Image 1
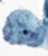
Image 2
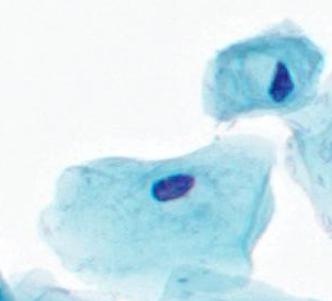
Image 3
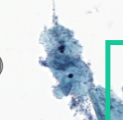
Cervical cytology, Papanicolaou stain.
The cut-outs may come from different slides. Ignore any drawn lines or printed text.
{"image_1": "Gardnerella vaginalis", "image_2": "superficial squamous cell(s)", "image_3": "Gardnerella vaginalis"}